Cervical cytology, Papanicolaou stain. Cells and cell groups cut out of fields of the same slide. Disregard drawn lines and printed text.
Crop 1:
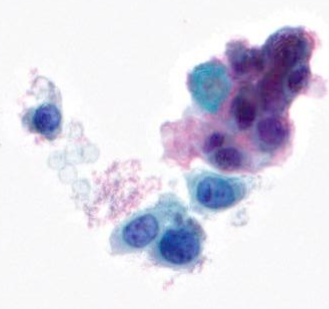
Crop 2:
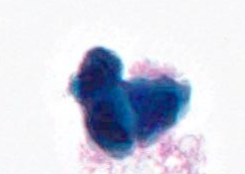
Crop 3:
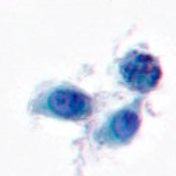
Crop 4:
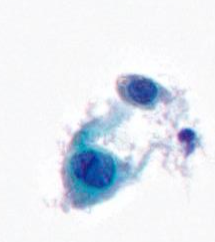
Crop 1: HSIL
Crop 2: HSIL
Crop 3: HSIL
Crop 4: HSIL